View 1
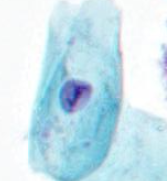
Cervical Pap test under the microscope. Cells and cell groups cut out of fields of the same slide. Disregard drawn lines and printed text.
{"finding": "squamous metaplasia", "category": "non-neoplastic finding"}
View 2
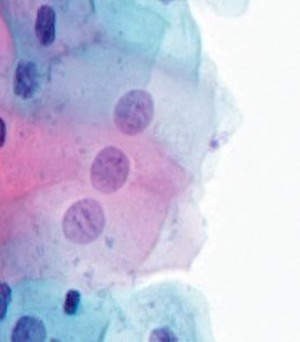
{"finding": "squamous cell(s) with repair", "category": "non-neoplastic finding"}
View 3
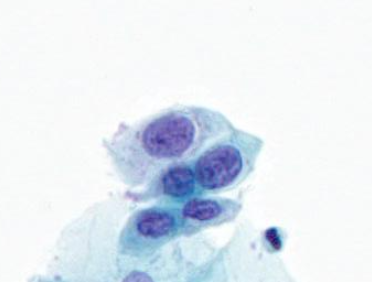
{"finding": "HSIL", "category": "epithelial cell abnormality, squamous"}
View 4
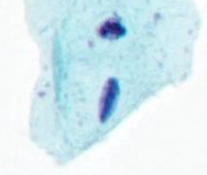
{"finding": "superficial squamous cell(s)", "category": "normal cellular component"}
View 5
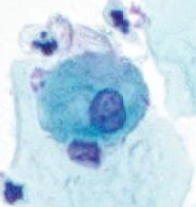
{"finding": "LSIL", "category": "epithelial cell abnormality, squamous"}